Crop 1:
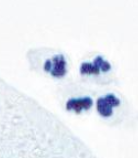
Gynecologic cytology (Pap test).
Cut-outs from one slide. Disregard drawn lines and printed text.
Finding: neutrophil(s)
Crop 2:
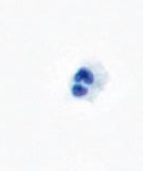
Finding: neutrophil(s)
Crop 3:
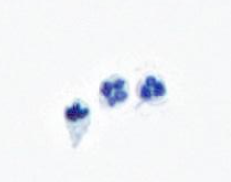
Finding: neutrophil(s)
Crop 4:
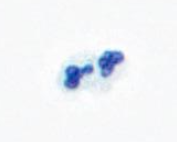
Finding: neutrophil(s)